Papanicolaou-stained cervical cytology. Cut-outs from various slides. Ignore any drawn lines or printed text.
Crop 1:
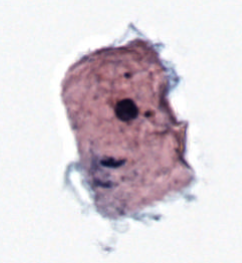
Finding: superficial squamous cell(s)
Category: normal cellular component
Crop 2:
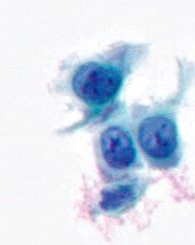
Finding: high-grade squamous intraepithelial lesion (HSIL)
Category: epithelial cell abnormality, squamous
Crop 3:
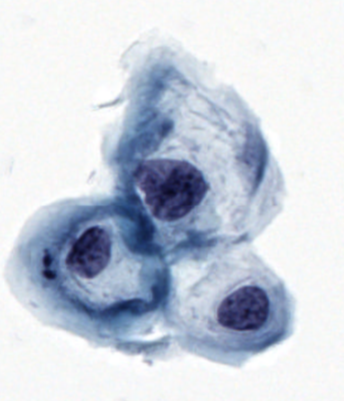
Finding: LSIL
Category: epithelial cell abnormality, squamous
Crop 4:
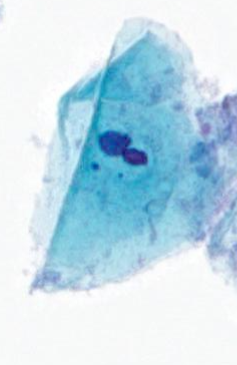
Finding: intermediate squamous cell(s)
Category: normal cellular component
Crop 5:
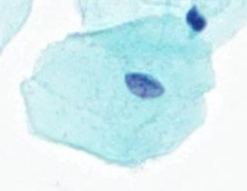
Finding: intermediate squamous cell(s)
Category: normal cellular component